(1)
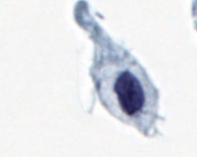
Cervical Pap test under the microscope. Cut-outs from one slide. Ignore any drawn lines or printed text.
Finding: atypical squamous cells, cannot exclude HSIL (ASC-H)
Category: epithelial cell abnormality, squamous
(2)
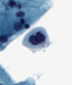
Finding: atypical squamous cells, cannot exclude HSIL (ASC-H)
Category: epithelial cell abnormality, squamous
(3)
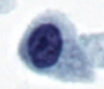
Finding: atypical squamous cells, cannot exclude HSIL (ASC-H)
Category: epithelial cell abnormality, squamous
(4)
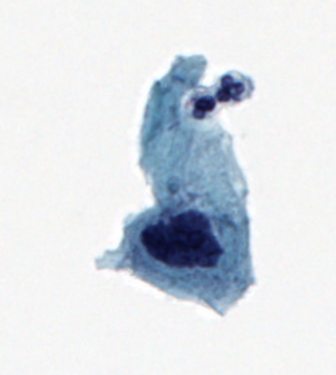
Finding: atypical squamous cells, cannot exclude HSIL (ASC-H)
Category: epithelial cell abnormality, squamous
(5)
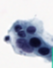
Finding: atypical squamous cells, cannot exclude HSIL (ASC-H)
Category: epithelial cell abnormality, squamous
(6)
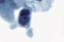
Finding: atypical squamous cells, cannot exclude HSIL (ASC-H)
Category: epithelial cell abnormality, squamous